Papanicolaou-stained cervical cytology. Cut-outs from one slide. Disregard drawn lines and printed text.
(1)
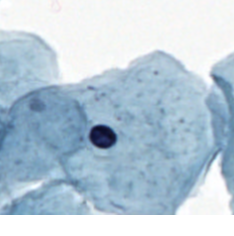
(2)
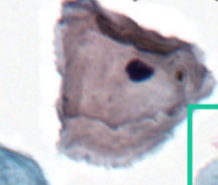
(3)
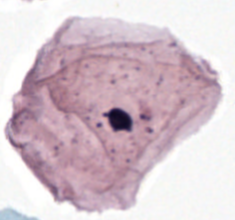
Image 1: intermediate squamous cell(s)
Image 2: superficial squamous cell(s)
Image 3: superficial squamous cell(s)